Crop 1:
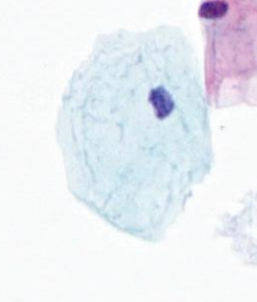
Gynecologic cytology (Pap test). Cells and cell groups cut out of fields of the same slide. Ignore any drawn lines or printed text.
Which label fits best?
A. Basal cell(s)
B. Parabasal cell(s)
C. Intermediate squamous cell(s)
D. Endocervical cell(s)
C. Intermediate squamous cell(s)
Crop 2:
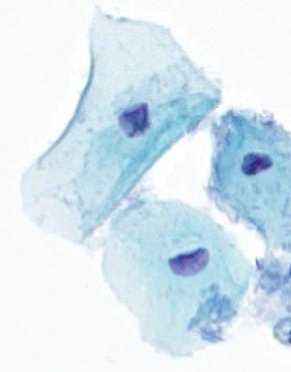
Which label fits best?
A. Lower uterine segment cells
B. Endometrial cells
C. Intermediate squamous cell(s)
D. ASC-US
C. Intermediate squamous cell(s)